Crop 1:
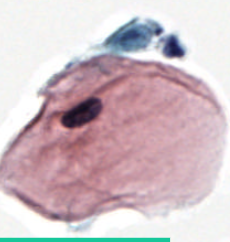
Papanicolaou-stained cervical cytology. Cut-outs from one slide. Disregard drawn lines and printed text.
{"finding": "superficial squamous cell(s)", "category": "normal cellular component"}
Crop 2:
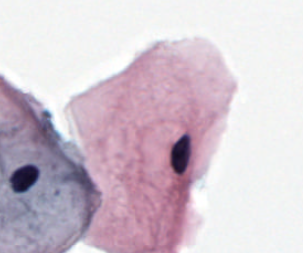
{"finding": "superficial squamous cell(s)", "category": "normal cellular component"}